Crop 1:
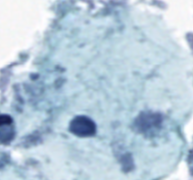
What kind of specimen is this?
Papanicolaou-stained cervical cytology.
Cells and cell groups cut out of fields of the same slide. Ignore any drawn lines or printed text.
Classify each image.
Superficial squamous cell(s).
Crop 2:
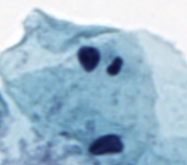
Interpretation: superficial squamous cell(s).
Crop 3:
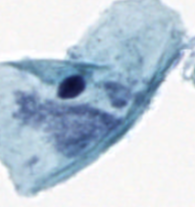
Superficial squamous cell(s). Category: normal cellular component.